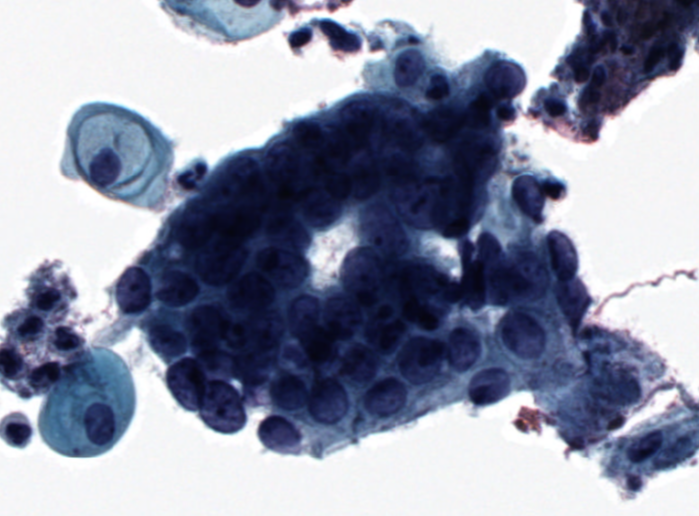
Papanicolaou-stained cervical cytology.
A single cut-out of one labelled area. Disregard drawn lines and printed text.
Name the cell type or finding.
The finding here is endocervical cell(s).